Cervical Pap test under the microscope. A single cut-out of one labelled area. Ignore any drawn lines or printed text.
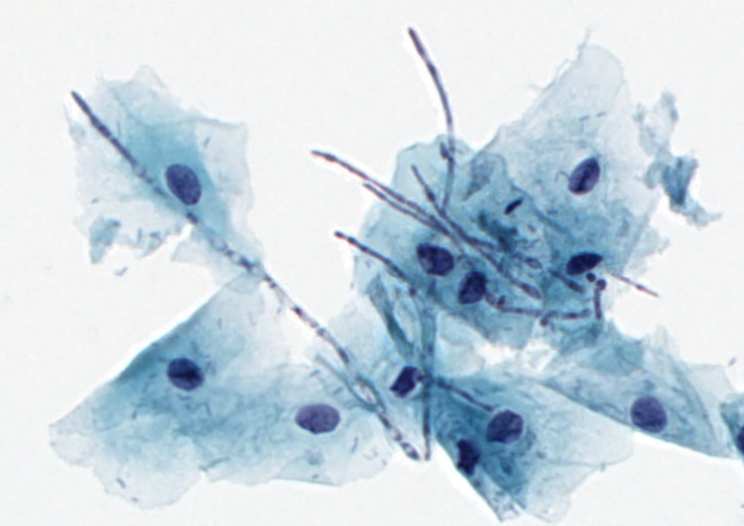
Seen here: Candida spp. (category: organism).